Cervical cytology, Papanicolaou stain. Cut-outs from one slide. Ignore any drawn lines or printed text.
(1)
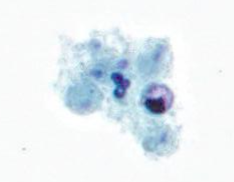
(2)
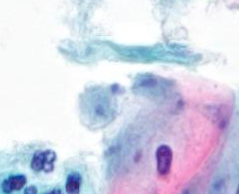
Image 1: Trichomonas vaginalis
Image 2: Trichomonas vaginalis